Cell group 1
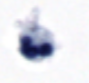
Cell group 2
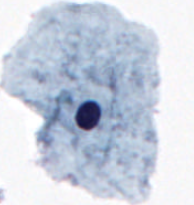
Cervical Pap test under the microscope.
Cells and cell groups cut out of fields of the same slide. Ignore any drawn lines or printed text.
Cell group 1: neutrophil(s)
Cell group 2: superficial squamous cell(s)